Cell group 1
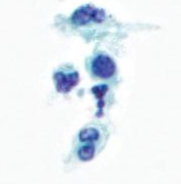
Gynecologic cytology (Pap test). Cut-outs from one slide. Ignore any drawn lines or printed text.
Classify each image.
Read as polymorphonuclear neutrophil(s).
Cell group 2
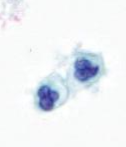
Interpretation: polymorphonuclear neutrophil(s).
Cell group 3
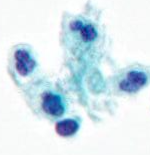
Polymorphonuclear neutrophil(s).
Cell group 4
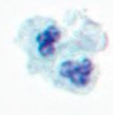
The finding here is polymorphonuclear neutrophil(s).
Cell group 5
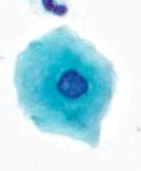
Squamous metaplasia.
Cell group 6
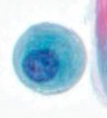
Parabasal cell(s).